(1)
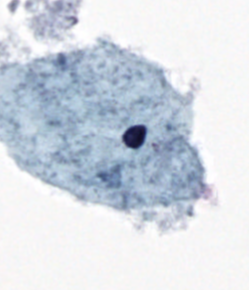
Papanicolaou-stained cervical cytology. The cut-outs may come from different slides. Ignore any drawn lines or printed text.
Superficial squamous cell(s).
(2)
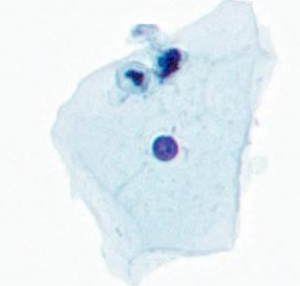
This shows superficial squamous cell(s).
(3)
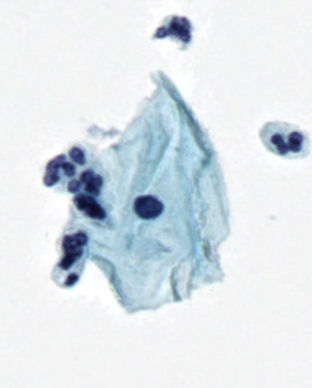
This shows superficial squamous cell(s).
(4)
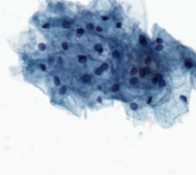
Gardnerella vaginalis. Category: organism.
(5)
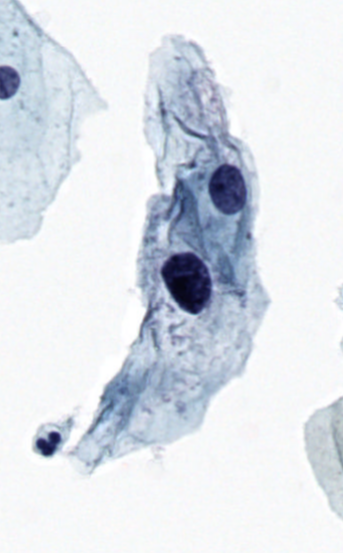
The finding here is low-grade squamous intraepithelial lesion (LSIL).
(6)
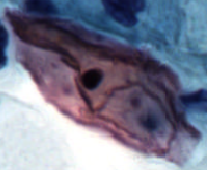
Low-grade squamous intraepithelial lesion (LSIL). Category: epithelial cell abnormality, squamous.
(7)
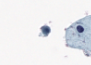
Interpretation: Trichomonas vaginalis.
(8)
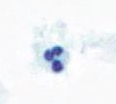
Interpretation: polymorphonuclear neutrophil(s).